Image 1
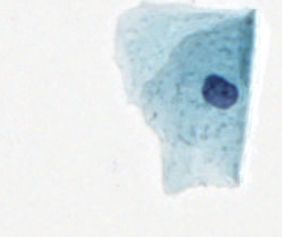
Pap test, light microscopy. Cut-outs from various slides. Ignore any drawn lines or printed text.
Finding: intermediate squamous cell(s)
Category: normal cellular component
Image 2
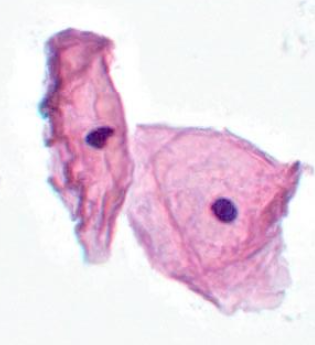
Finding: superficial squamous cell(s)
Category: normal cellular component
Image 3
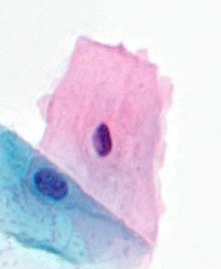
Finding: superficial squamous cell(s)
Category: normal cellular component
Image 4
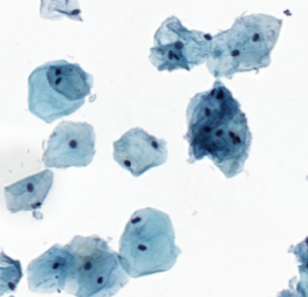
Finding: intermediate squamous cell(s)
Category: normal cellular component
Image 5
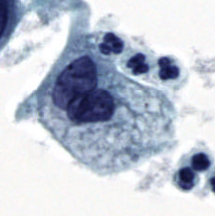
Finding: low-grade squamous intraepithelial lesion (LSIL)
Category: epithelial cell abnormality, squamous
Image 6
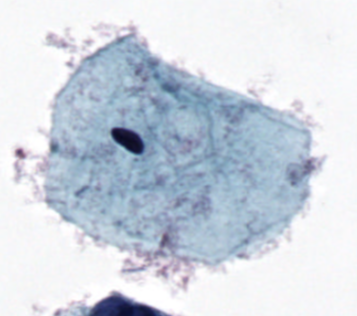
Finding: superficial squamous cell(s)
Category: normal cellular component